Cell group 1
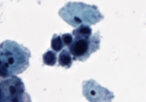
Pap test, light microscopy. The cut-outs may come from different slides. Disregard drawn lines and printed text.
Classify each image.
Atypical squamous cells, cannot exclude HSIL (ASC-H).
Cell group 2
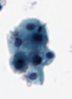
Parabasal cell(s).
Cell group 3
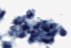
The finding here is neutrophil(s).
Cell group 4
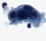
Seen here: endocervical glandular cell(s) (category: normal cellular component).
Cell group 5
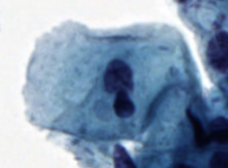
Read as intermediate squamous cell(s).
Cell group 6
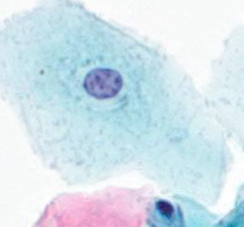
Intermediate squamous cell(s). Category: normal cellular component.